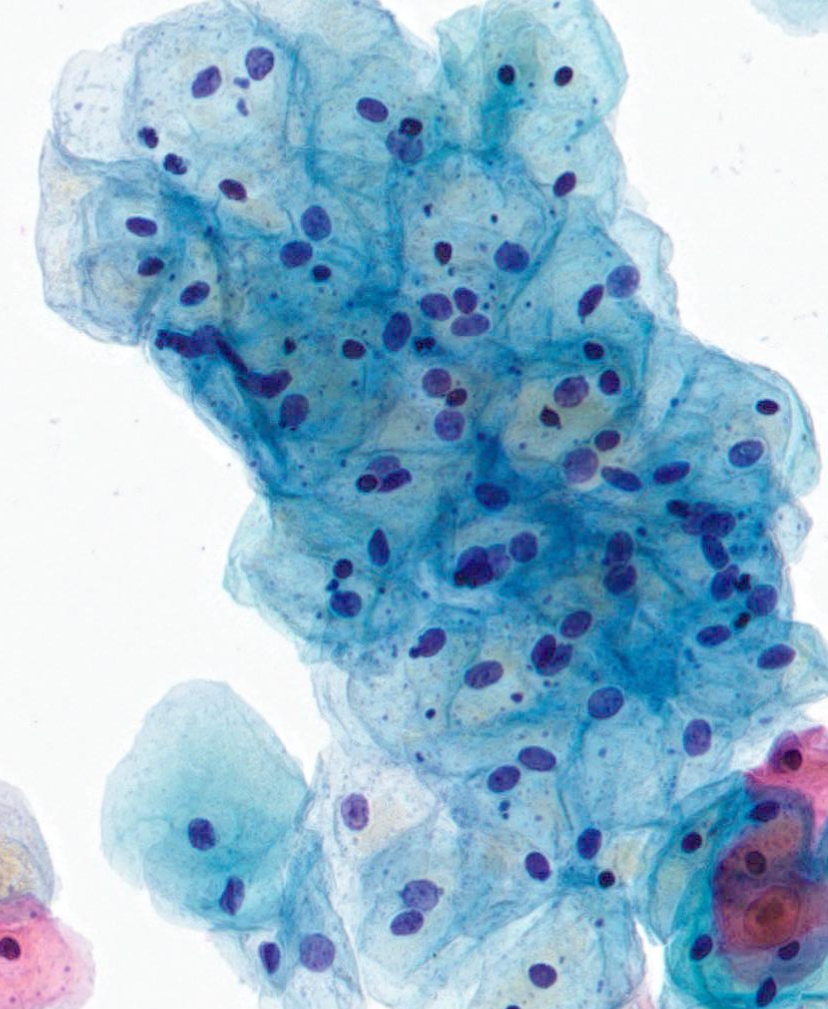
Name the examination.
Cervical Pap test under the microscope.
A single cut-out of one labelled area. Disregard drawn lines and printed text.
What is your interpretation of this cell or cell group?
Read as intermediate squamous cell(s).